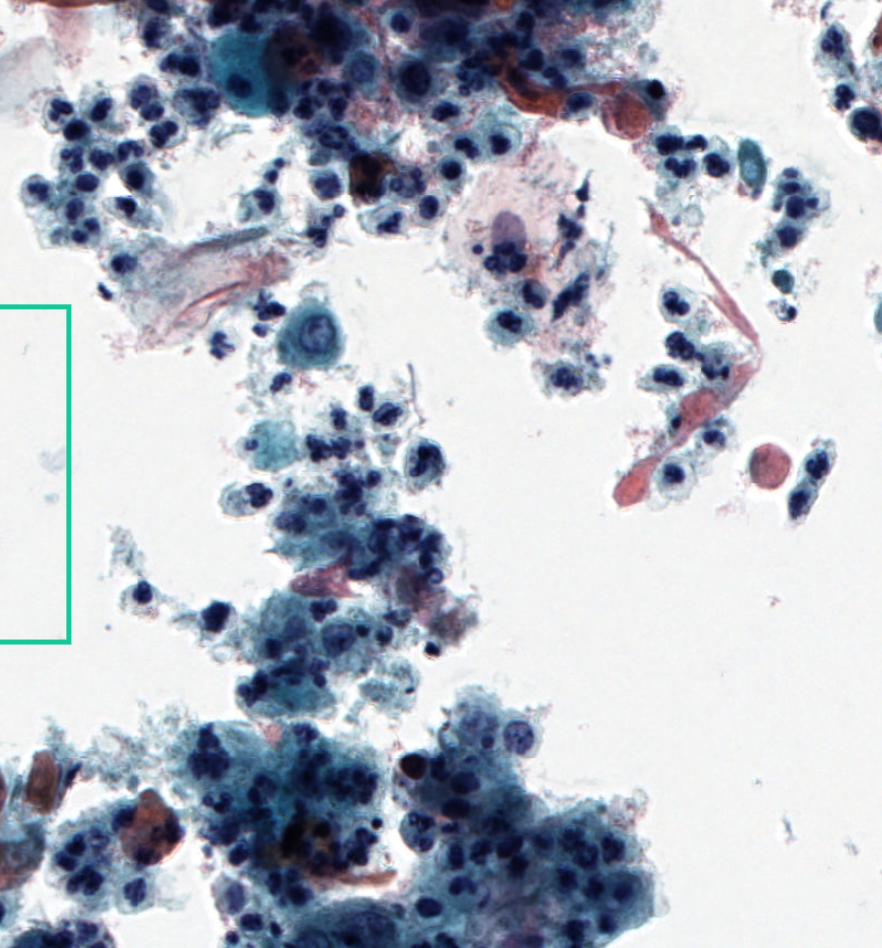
Cervical cytology, Papanicolaou stain.
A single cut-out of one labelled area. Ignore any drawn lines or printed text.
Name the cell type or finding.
Squamous cell carcinoma (SCC).